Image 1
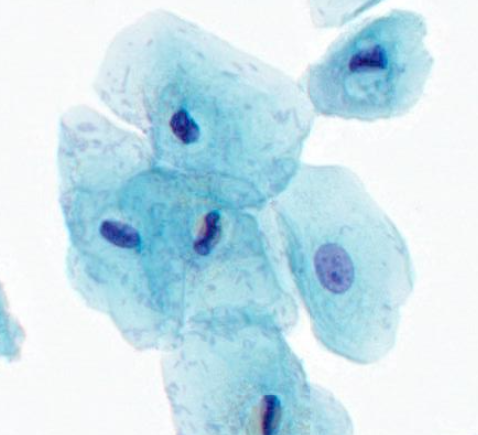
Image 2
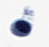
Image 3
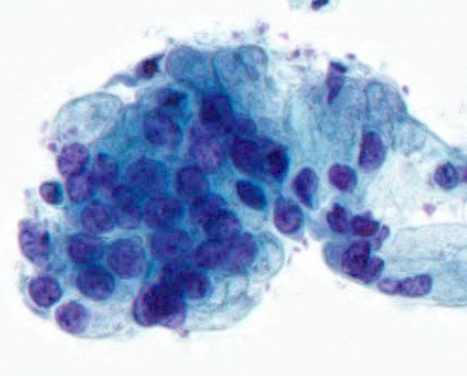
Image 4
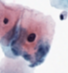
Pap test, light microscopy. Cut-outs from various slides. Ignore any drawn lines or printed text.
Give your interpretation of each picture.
Image 1: intermediate squamous cell(s)
Image 2: ASC-H
Image 3: endocervical cell(s)
Image 4: intermediate squamous cell(s)